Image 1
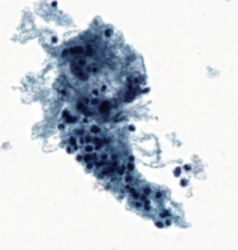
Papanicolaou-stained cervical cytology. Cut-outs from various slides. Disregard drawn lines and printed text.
Polymorphonuclear neutrophil(s).
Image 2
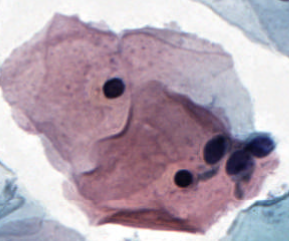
The finding here is superficial squamous cell(s).